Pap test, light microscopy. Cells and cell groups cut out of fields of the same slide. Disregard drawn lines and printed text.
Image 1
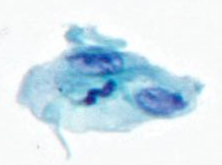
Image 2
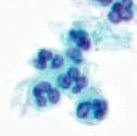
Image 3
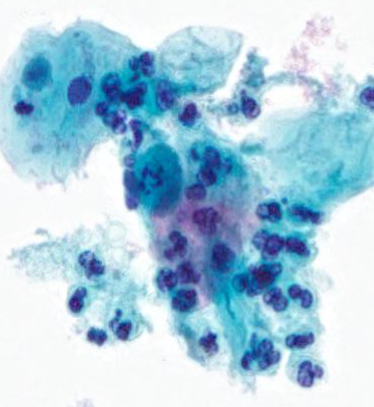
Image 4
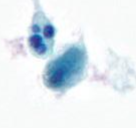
Image 1: intermediate squamous cell(s)
Image 2: neutrophil(s)
Image 3: neutrophil(s)
Image 4: Trichomonas vaginalis